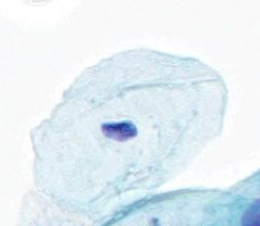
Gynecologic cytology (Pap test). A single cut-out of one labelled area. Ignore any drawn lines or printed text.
This shows superficial squamous cell(s).